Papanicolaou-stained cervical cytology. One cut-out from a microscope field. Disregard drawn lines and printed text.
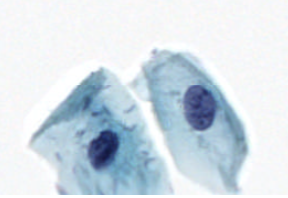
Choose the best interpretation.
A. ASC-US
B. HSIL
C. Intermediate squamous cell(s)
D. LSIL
A. ASC-US